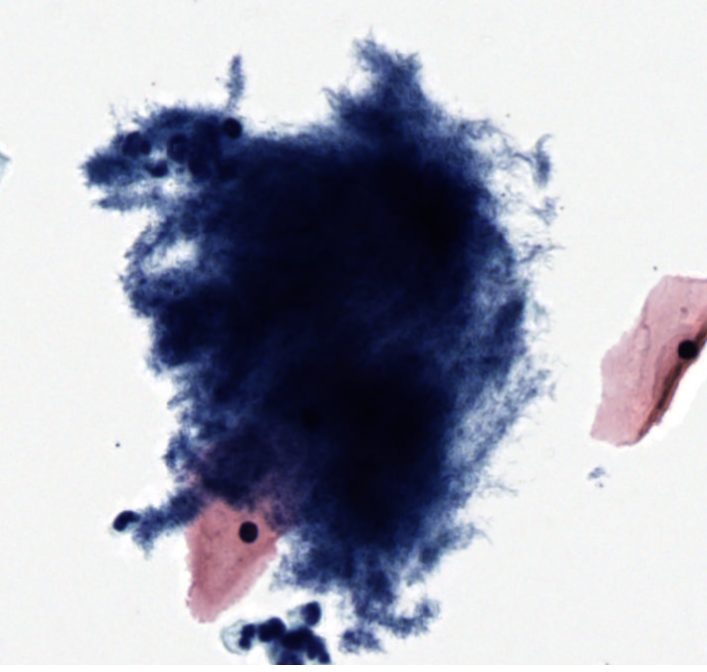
Gynecologic cytology (Pap test).
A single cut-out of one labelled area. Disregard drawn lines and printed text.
Finding: Actinomyces spp.
Category: organism